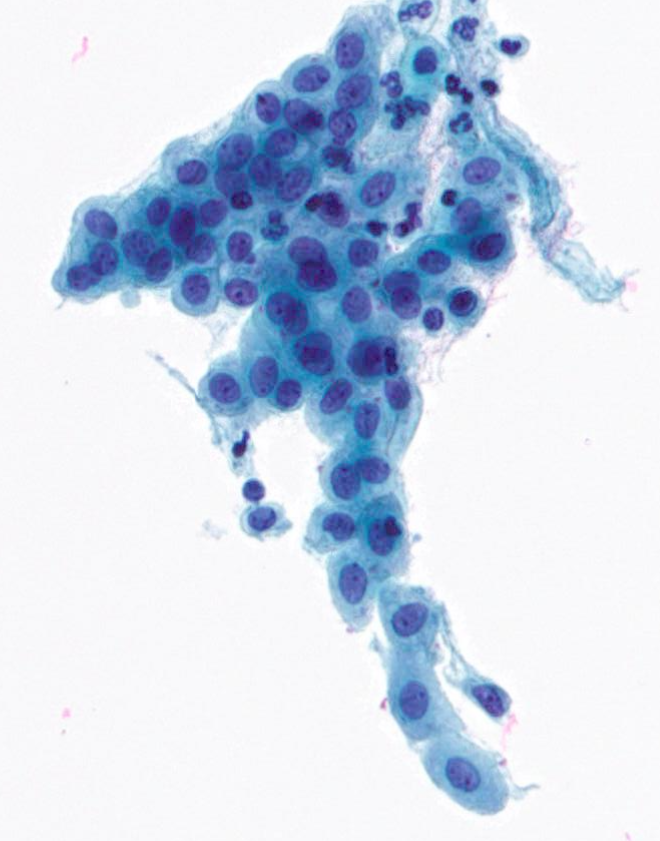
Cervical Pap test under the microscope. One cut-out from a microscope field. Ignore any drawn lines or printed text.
Read as parabasal cell(s).